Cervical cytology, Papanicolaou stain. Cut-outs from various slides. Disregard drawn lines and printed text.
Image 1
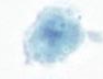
Seen here: Trichomonas vaginalis (category: organism).
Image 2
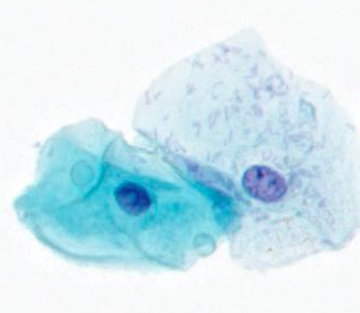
Seen here: intermediate squamous cell(s) (category: normal cellular component).
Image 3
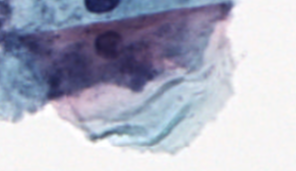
Superficial squamous cell(s). Category: normal cellular component.
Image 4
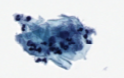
Interpretation: polymorphonuclear neutrophil(s).
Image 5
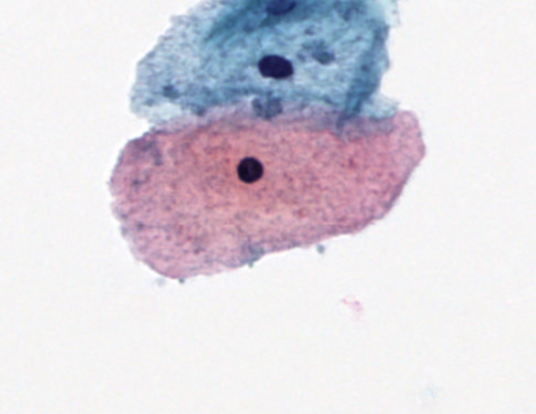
This shows superficial squamous cell(s).
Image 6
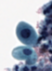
Interpretation: parabasal cell(s).